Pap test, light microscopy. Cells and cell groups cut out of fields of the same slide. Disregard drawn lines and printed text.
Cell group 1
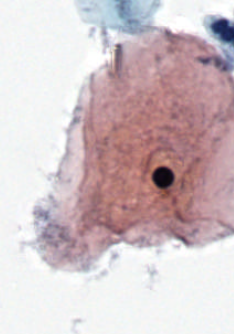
Interpretation: superficial squamous cell(s).
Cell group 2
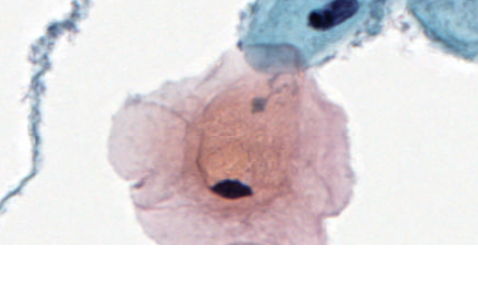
The finding here is superficial squamous cell(s).
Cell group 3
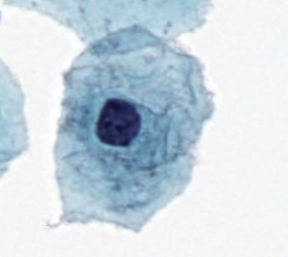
Intermediate squamous cell(s). Category: normal cellular component.
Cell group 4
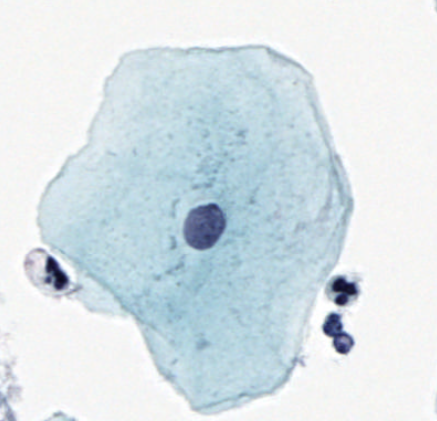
Interpretation: intermediate squamous cell(s).
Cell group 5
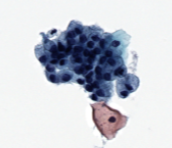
Endocervical glandular cell(s). Category: normal cellular component.